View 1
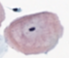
Cervical cytology, Papanicolaou stain.
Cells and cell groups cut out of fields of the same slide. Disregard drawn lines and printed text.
Finding: superficial squamous cell(s)
Category: normal cellular component
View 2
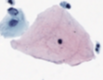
Finding: superficial squamous cell(s)
Category: normal cellular component
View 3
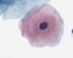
Finding: superficial squamous cell(s)
Category: normal cellular component
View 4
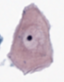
Finding: superficial squamous cell(s)
Category: normal cellular component